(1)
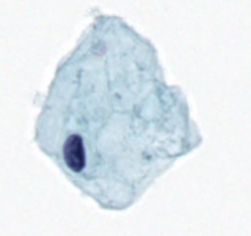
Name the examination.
Cervical cytology, Papanicolaou stain.
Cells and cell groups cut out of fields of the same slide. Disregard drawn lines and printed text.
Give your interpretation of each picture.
Seen here: intermediate squamous cell(s) (category: normal cellular component).
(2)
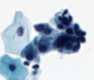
Seen here: squamous metaplasia (category: non-neoplastic finding).
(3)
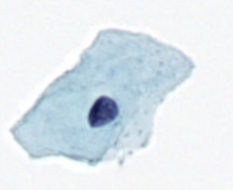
The finding here is intermediate squamous cell(s).
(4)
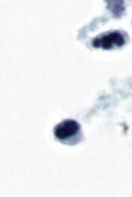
Polymorphonuclear neutrophil(s).
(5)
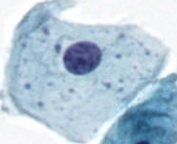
Intermediate squamous cell(s).
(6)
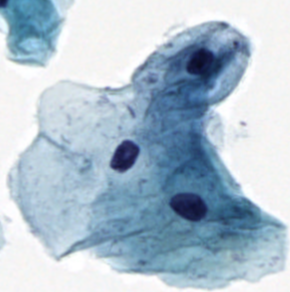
Read as intermediate squamous cell(s).
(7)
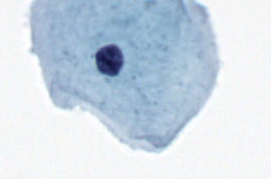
This shows intermediate squamous cell(s).
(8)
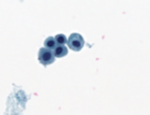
Seen here: squamous metaplasia (category: non-neoplastic finding).